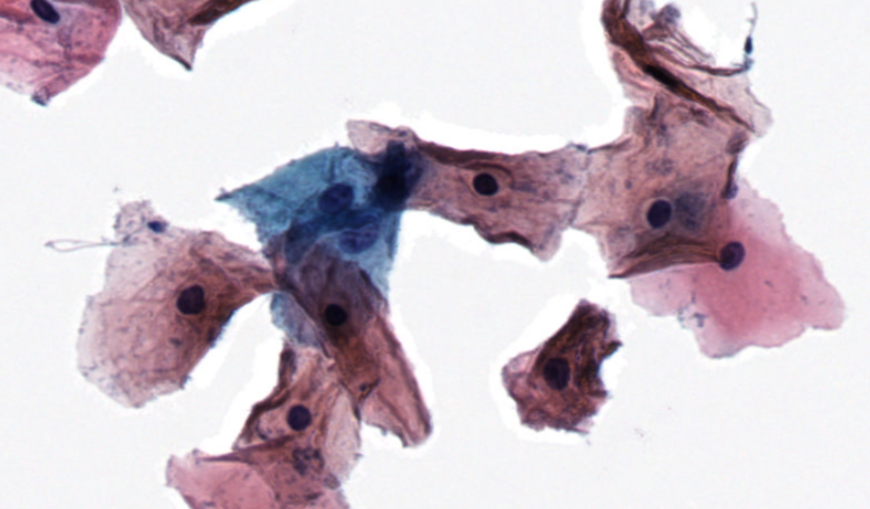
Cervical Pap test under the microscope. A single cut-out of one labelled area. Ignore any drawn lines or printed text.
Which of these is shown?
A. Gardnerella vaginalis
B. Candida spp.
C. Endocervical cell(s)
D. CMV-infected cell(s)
B. Candida spp.